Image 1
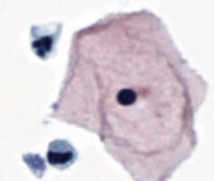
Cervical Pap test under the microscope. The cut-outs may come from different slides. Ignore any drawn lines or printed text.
Superficial squamous cell(s). Category: normal cellular component.
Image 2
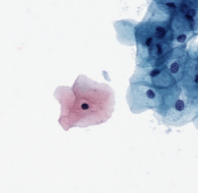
Read as intermediate squamous cell(s).
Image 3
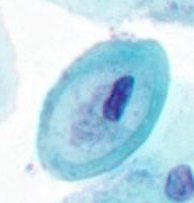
The finding here is atypical squamous cells, cannot exclude HSIL (ASC-H).
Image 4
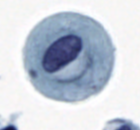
Interpretation: squamous metaplasia.